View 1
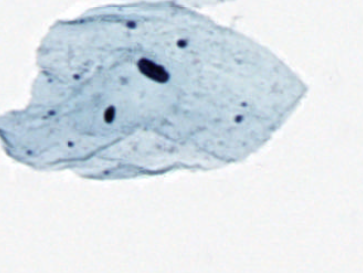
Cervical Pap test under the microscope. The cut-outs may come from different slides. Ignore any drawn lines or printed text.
Finding: superficial squamous cell(s)
Category: normal cellular component
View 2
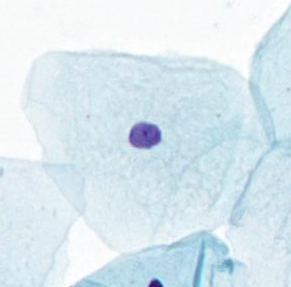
Finding: intermediate squamous cell(s)
Category: normal cellular component
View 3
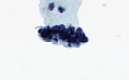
Finding: HSIL
Category: epithelial cell abnormality, squamous
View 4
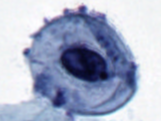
Finding: atypical squamous cells of undetermined significance (ASC-US)
Category: epithelial cell abnormality, squamous